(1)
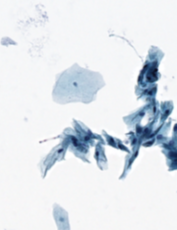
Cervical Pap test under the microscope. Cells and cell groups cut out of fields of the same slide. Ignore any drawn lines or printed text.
Finding: Candida spp.
Category: organism
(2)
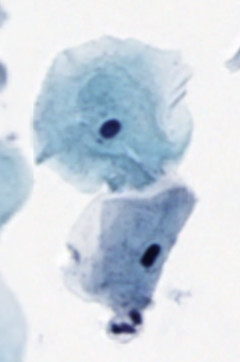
Finding: superficial squamous cell(s)
Category: normal cellular component
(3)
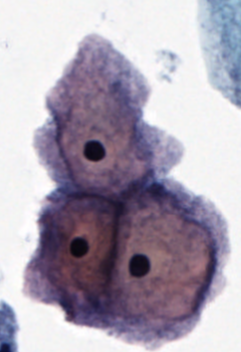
Finding: superficial squamous cell(s)
Category: normal cellular component